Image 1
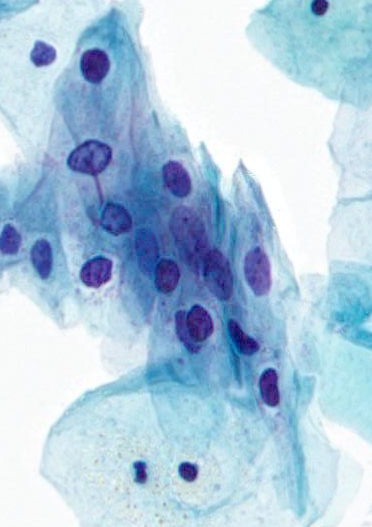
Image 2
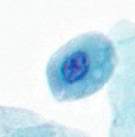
Cervical Pap test under the microscope.
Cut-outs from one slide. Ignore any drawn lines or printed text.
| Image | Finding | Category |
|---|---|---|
| 1 | ASC-US | epithelial cell abnormality, squamous |
| 2 | parabasal cell(s) | normal cellular component |